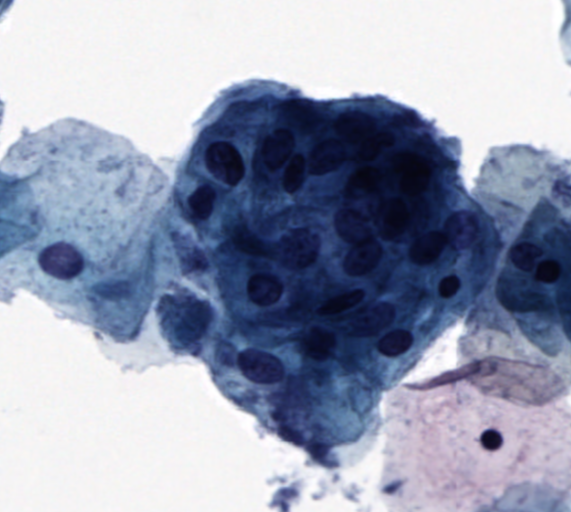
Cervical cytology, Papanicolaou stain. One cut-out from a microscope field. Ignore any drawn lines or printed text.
This shows low-grade squamous intraepithelial lesion (LSIL).